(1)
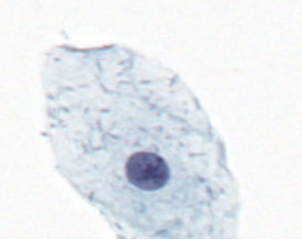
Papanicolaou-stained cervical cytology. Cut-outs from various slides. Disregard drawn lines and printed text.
Finding: intermediate squamous cell(s)
Category: normal cellular component
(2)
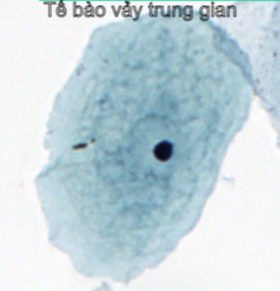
Finding: superficial squamous cell(s)
Category: normal cellular component